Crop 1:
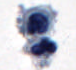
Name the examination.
Cervical cytology, Papanicolaou stain.
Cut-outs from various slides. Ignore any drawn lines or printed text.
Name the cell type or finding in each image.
Polymorphonuclear neutrophil(s).
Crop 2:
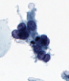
Read as high-grade squamous intraepithelial lesion (HSIL).
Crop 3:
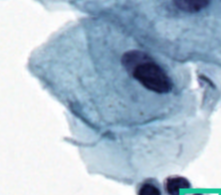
The finding here is superficial squamous cell(s).
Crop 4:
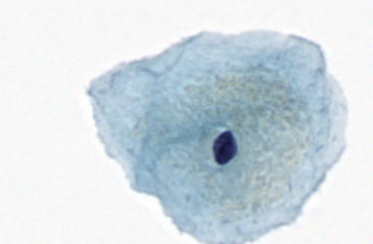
This shows superficial squamous cell(s).
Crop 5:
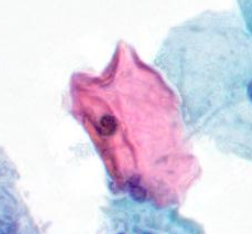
Superficial squamous cell(s). Category: normal cellular component.
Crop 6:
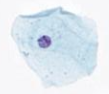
This shows intermediate squamous cell(s).